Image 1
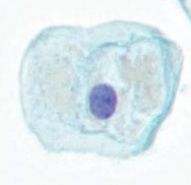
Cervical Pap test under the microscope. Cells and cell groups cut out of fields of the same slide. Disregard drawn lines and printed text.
{"finding": "intermediate squamous cell(s)", "category": "normal cellular component"}
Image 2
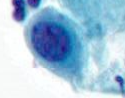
{"finding": "squamous metaplasia", "category": "non-neoplastic finding"}
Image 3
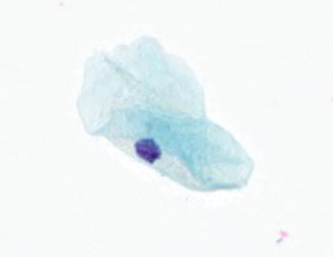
{"finding": "intermediate squamous cell(s)", "category": "normal cellular component"}
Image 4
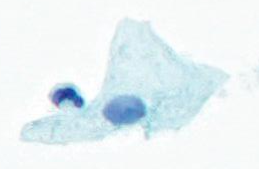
{"finding": "intermediate squamous cell(s)", "category": "normal cellular component"}